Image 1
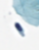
Pap test, light microscopy.
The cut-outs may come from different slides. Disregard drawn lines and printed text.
Read as endocervical glandular cell(s).
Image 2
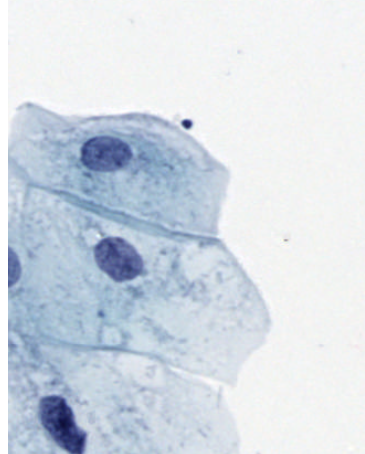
Seen here: atypical squamous cells of undetermined significance (ASC-US) (category: epithelial cell abnormality, squamous).
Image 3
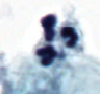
This shows polymorphonuclear neutrophil(s).
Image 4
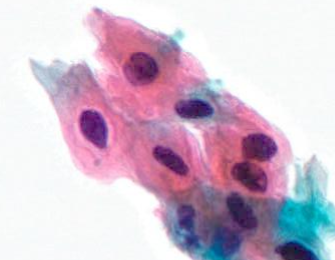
Atypical squamous cells of undetermined significance (ASC-US).
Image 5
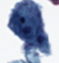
Read as Gardnerella vaginalis (shift in flora suggestive of bacterial vaginosis).
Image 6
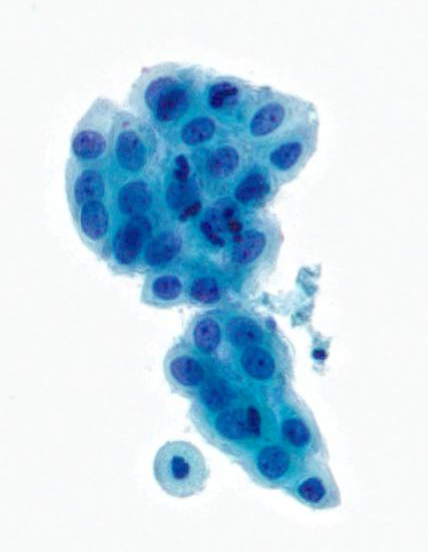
Parabasal cell(s). Category: normal cellular component.